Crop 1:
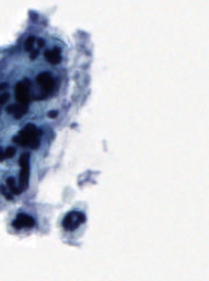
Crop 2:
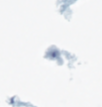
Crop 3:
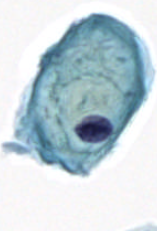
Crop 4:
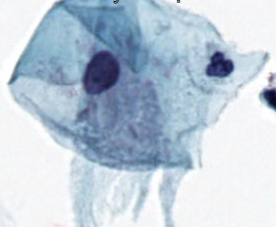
Gynecologic cytology (Pap test).
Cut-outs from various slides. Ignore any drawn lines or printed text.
{"crop_1": "neutrophil(s)", "crop_2": "Trichomonas vaginalis", "crop_3": "intermediate squamous cell(s)", "crop_4": "intermediate squamous cell(s)"}